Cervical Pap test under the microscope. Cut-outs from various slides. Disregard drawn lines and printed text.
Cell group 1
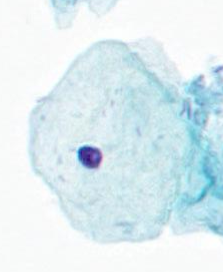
Finding: superficial squamous cell(s)
Category: normal cellular component
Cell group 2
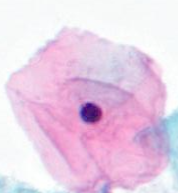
Finding: superficial squamous cell(s)
Category: normal cellular component
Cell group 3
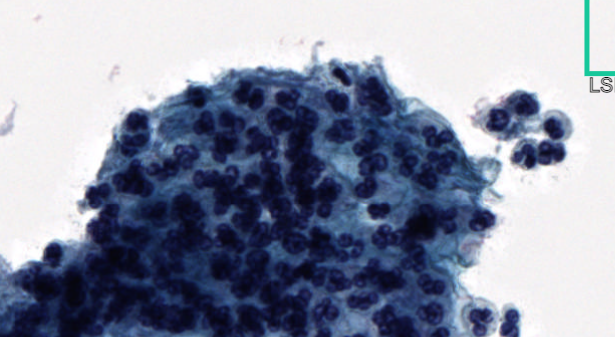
Finding: polymorphonuclear neutrophil(s)